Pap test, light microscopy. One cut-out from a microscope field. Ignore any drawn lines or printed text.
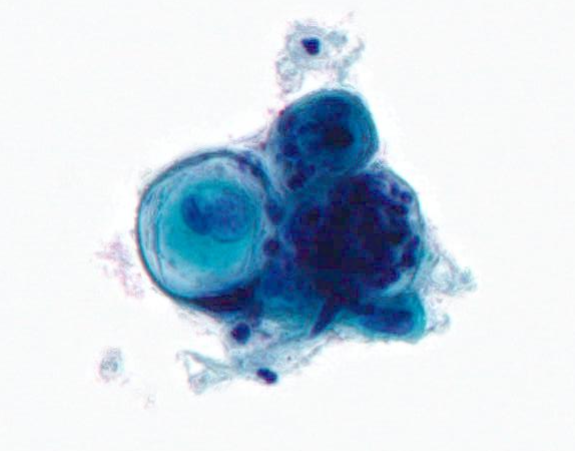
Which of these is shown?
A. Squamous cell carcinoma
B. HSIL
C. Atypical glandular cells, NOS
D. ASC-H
A. Squamous cell carcinoma